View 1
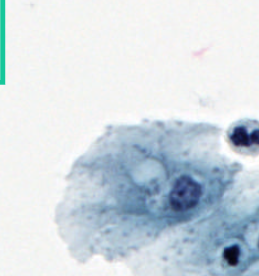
Pap test, light microscopy.
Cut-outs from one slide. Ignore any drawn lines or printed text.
The finding here is intermediate squamous cell(s).
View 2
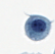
Seen here: basal cell(s) (category: normal cellular component).
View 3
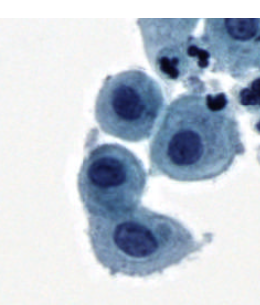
Parabasal cell(s).
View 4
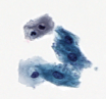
Squamous metaplasia. Category: non-neoplastic finding.
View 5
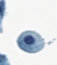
Read as parabasal cell(s).
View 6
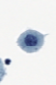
This shows squamous cell(s) with repair.